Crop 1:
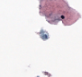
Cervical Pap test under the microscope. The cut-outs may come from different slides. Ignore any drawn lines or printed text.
Finding: Trichomonas vaginalis
Category: organism
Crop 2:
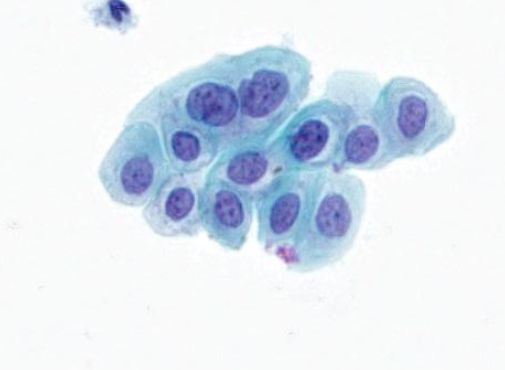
Finding: atypical squamous cells, cannot exclude HSIL (ASC-H)
Category: epithelial cell abnormality, squamous
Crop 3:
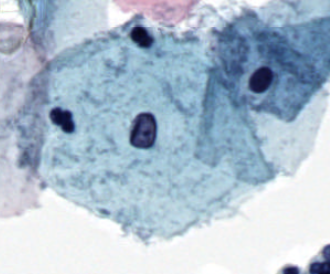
Finding: shift in flora suggestive of bacterial vaginosis
Category: organism
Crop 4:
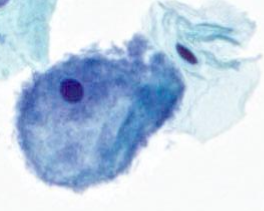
Finding: shift in flora suggestive of bacterial vaginosis
Category: organism
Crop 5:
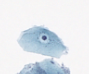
Finding: squamous cell(s) with a perinuclear halo